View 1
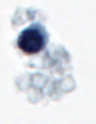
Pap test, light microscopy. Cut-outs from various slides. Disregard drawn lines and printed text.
Lymphocyte(s).
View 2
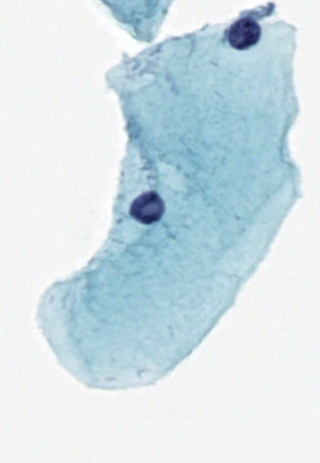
The finding here is intermediate squamous cell(s).
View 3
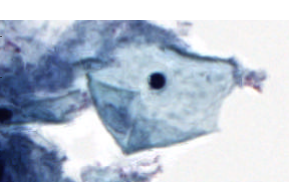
Read as superficial squamous cell(s).
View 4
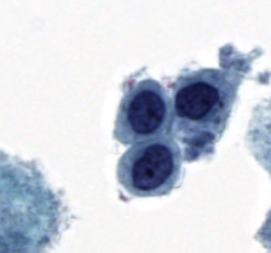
This shows ASC-H.
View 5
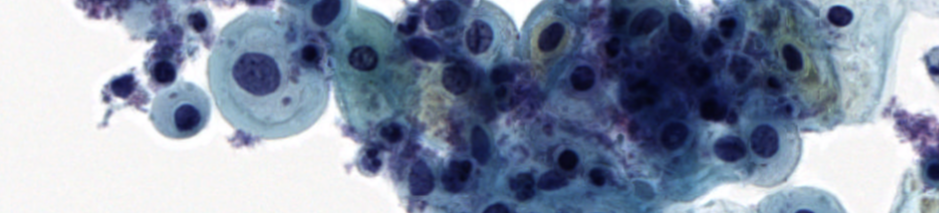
Read as parabasal cell(s).